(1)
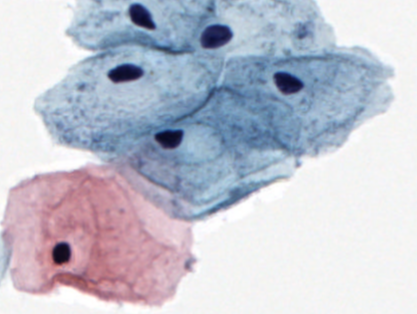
Papanicolaou-stained cervical cytology.
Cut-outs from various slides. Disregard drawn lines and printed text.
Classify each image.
Superficial squamous cell(s). Category: normal cellular component.
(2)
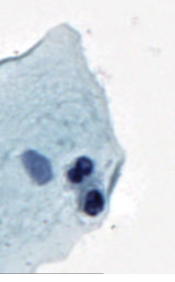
Interpretation: intermediate squamous cell(s).